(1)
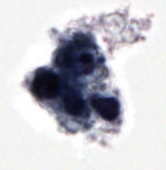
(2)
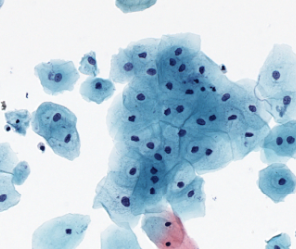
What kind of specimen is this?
Gynecologic cytology (Pap test).
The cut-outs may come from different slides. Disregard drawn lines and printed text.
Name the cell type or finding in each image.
Image 1: high-grade squamous intraepithelial lesion (HSIL)
Image 2: intermediate squamous cell(s)